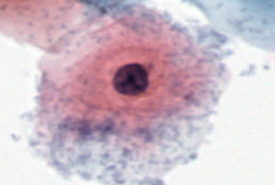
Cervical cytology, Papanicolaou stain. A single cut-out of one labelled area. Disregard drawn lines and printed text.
Interpretation: Gardnerella vaginalis.